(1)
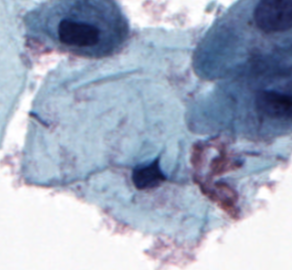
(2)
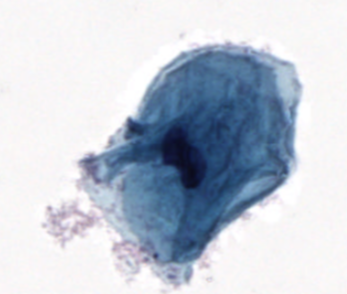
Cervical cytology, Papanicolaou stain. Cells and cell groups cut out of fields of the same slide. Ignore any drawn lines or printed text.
Image 1: intermediate squamous cell(s)
Image 2: intermediate squamous cell(s)